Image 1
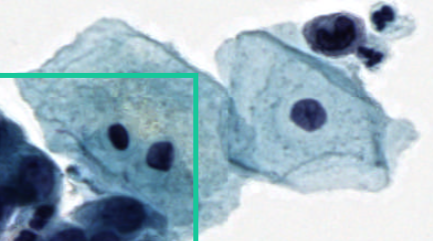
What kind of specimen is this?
Gynecologic cytology (Pap test).
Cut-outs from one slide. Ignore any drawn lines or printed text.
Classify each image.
This shows intermediate squamous cell(s).
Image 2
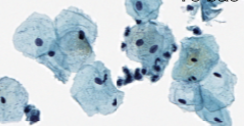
This shows intermediate squamous cell(s).
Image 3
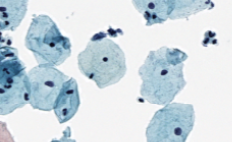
The finding here is intermediate squamous cell(s).
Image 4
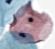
This shows superficial squamous cell(s).
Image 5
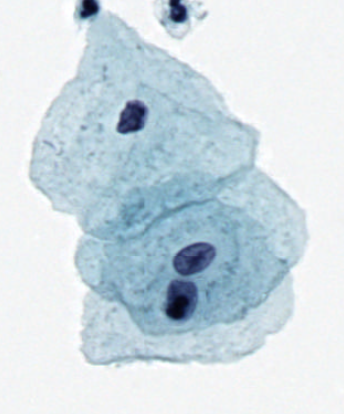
Read as intermediate squamous cell(s).
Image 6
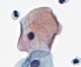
The finding here is superficial squamous cell(s).
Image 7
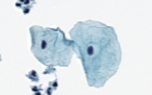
Seen here: intermediate squamous cell(s) (category: normal cellular component).
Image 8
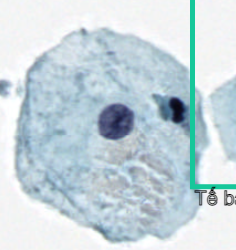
Interpretation: intermediate squamous cell(s).